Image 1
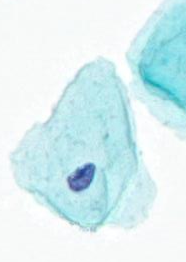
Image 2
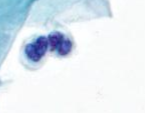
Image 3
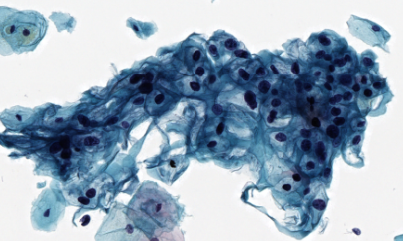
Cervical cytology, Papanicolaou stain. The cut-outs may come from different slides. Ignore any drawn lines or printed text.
Image 1: intermediate squamous cell(s)
Image 2: polymorphonuclear neutrophil(s)
Image 3: LSIL